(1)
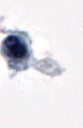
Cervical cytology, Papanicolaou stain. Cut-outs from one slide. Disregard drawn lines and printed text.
Finding: neutrophil(s)
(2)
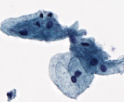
Finding: intermediate squamous cell(s)
Category: normal cellular component
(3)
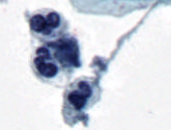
Finding: neutrophil(s)
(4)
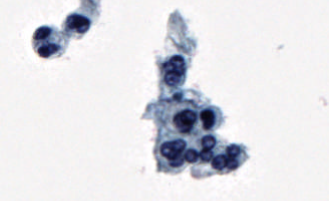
Finding: neutrophil(s)
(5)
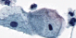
Finding: intermediate squamous cell(s)
Category: normal cellular component